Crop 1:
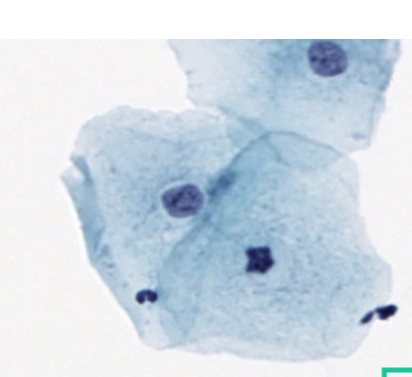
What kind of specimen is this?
Cervical cytology, Papanicolaou stain.
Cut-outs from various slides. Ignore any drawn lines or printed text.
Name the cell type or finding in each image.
Seen here: intermediate squamous cell(s) (category: normal cellular component).
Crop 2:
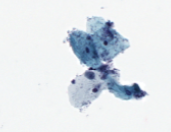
Gardnerella vaginalis (shift in flora suggestive of bacterial vaginosis). Category: organism.
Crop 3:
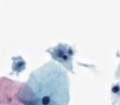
Interpretation: Trichomonas vaginalis.
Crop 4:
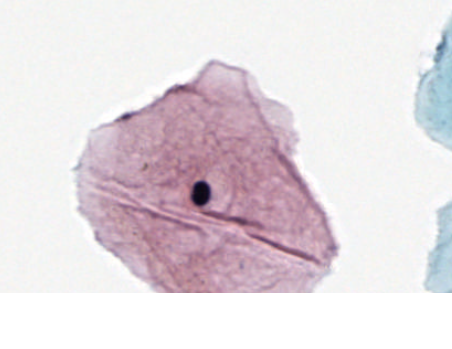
The finding here is superficial squamous cell(s).
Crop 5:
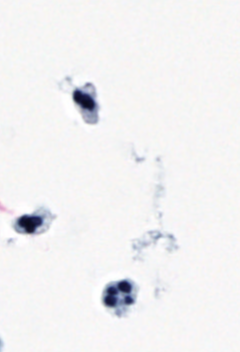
Neutrophil(s).
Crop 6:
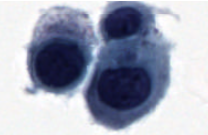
This shows high-grade squamous intraepithelial lesion (HSIL).
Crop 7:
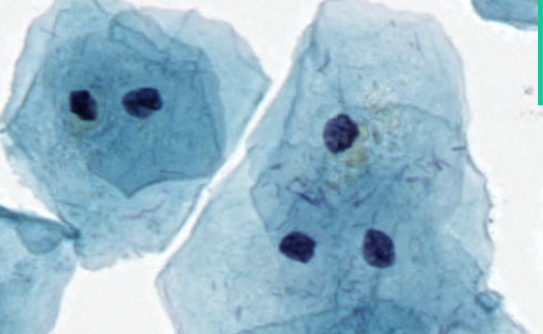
This shows intermediate squamous cell(s).
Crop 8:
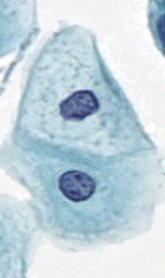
This shows intermediate squamous cell(s).